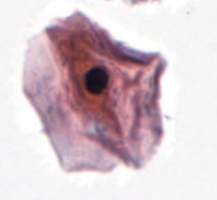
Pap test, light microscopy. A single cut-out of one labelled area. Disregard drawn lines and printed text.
Interpretation: superficial squamous cell(s).